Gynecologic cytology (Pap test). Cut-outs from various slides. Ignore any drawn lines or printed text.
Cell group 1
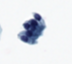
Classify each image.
Endocervical glandular cell(s).
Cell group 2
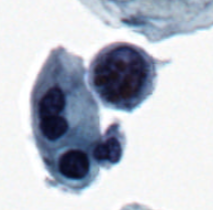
This shows HSIL.
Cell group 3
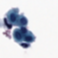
Squamous metaplasia. Category: non-neoplastic finding.